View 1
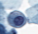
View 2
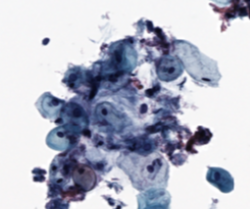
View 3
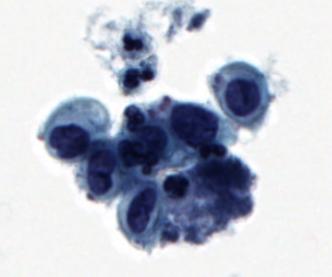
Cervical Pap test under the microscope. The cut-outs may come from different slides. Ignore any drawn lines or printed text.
View 1: squamous metaplasia
View 2: intermediate squamous cell(s)
View 3: atypical squamous cells, cannot exclude HSIL (ASC-H)